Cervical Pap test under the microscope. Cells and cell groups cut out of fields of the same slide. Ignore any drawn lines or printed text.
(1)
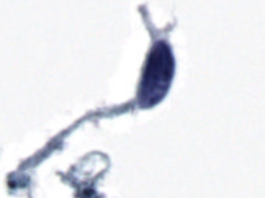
{"finding": "endocervical cell(s)", "category": "normal cellular component"}
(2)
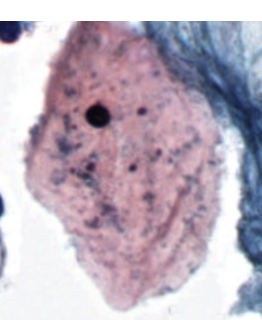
{"finding": "superficial squamous cell(s)", "category": "normal cellular component"}
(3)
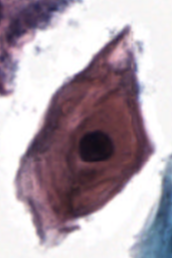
{"finding": "superficial squamous cell(s)", "category": "normal cellular component"}